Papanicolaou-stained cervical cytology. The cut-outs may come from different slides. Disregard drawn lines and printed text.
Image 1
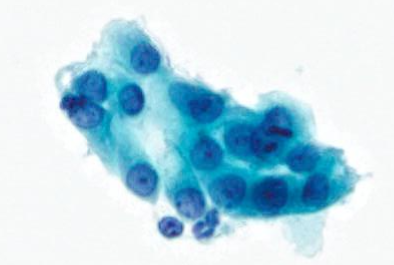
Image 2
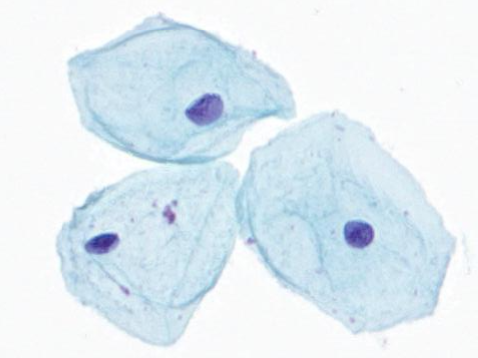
Image 1: endocervical glandular cell(s)
Image 2: intermediate squamous cell(s)